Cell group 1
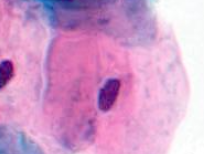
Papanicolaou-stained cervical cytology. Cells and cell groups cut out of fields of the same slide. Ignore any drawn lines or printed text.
{"finding": "superficial squamous cell(s)", "category": "normal cellular component"}
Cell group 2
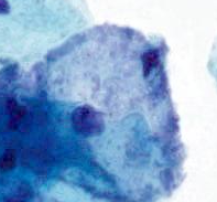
{"finding": "Gardnerella vaginalis", "category": "organism"}
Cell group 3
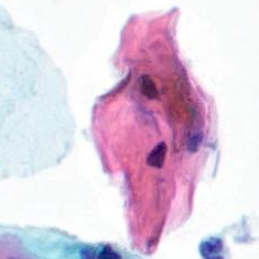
{"finding": "superficial squamous cell(s)", "category": "normal cellular component"}
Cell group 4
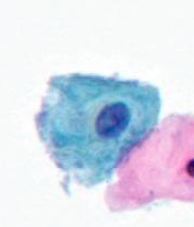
{"finding": "squamous metaplasia", "category": "non-neoplastic finding"}
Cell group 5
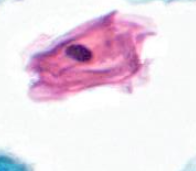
{"finding": "superficial squamous cell(s)", "category": "normal cellular component"}